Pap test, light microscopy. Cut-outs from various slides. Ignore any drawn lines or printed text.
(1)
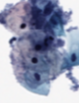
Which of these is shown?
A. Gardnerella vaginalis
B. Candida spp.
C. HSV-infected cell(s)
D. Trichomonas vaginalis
A. Gardnerella vaginalis
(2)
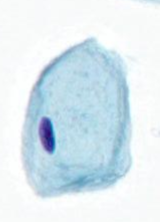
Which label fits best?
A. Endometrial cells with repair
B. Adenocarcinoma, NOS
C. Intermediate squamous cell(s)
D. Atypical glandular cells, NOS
C. Intermediate squamous cell(s)